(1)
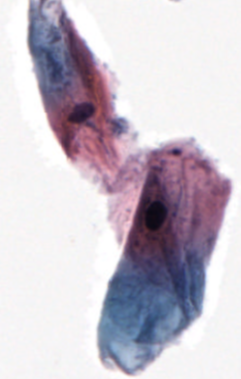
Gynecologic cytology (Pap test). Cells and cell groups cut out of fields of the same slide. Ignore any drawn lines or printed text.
Finding: superficial squamous cell(s)
Category: normal cellular component
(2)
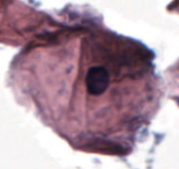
Finding: superficial squamous cell(s)
Category: normal cellular component
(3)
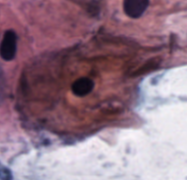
Finding: superficial squamous cell(s)
Category: normal cellular component
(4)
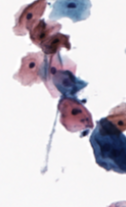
Finding: Candida spp.
Category: organism
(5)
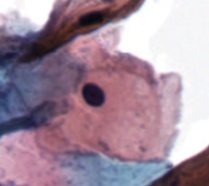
Finding: superficial squamous cell(s)
Category: normal cellular component
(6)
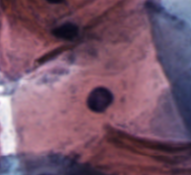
Finding: superficial squamous cell(s)
Category: normal cellular component